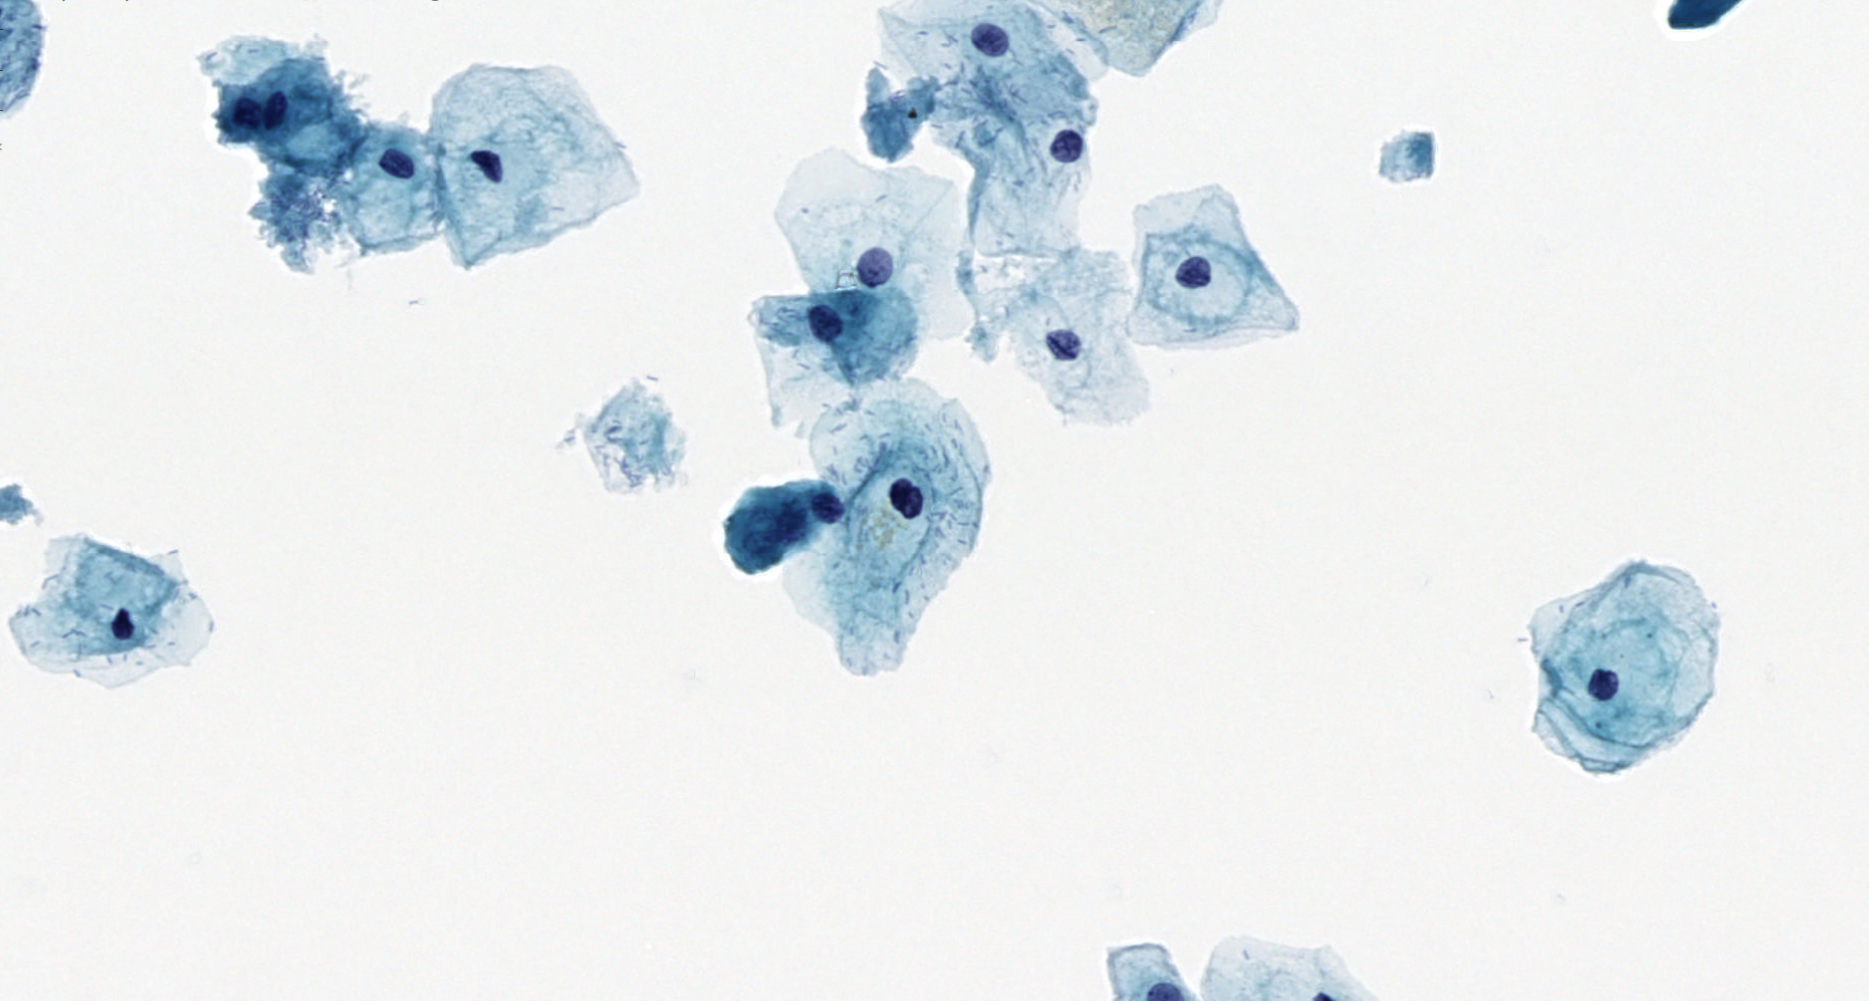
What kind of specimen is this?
Papanicolaou-stained cervical cytology.
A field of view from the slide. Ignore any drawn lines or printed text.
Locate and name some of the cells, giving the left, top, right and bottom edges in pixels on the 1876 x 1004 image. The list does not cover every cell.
1. Intermediate squamous cell(s): left=750, top=123, right=1321, bottom=700